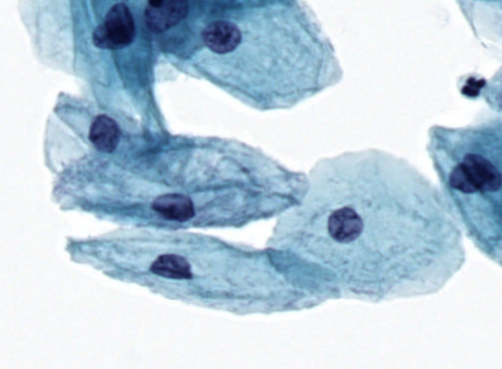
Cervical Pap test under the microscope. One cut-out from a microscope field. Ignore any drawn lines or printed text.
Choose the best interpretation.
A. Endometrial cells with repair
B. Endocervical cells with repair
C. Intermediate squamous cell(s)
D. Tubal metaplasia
C. Intermediate squamous cell(s)